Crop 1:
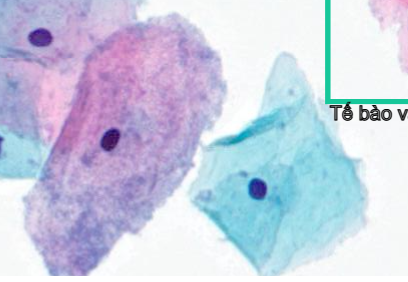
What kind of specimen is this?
Pap test, light microscopy.
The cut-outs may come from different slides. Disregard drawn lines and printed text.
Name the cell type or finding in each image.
Seen here: superficial squamous cell(s) (category: normal cellular component).
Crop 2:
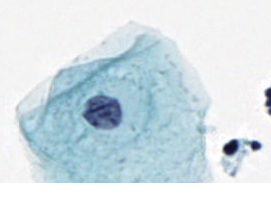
Read as intermediate squamous cell(s).
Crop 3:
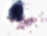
Seen here: HSV-infected cell(s) (category: organism).
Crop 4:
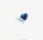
Read as polymorphonuclear neutrophil(s).